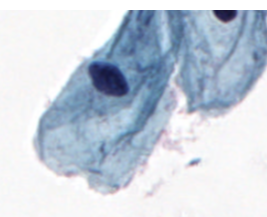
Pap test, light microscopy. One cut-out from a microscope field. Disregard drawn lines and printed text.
{"finding": "intermediate squamous cell(s)", "category": "normal cellular component"}